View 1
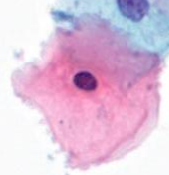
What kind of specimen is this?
Papanicolaou-stained cervical cytology.
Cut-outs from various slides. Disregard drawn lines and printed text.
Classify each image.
The finding here is superficial squamous cell(s).
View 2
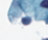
Read as Trichomonas vaginalis.
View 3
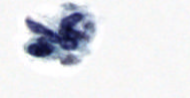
Read as polymorphonuclear neutrophil(s).